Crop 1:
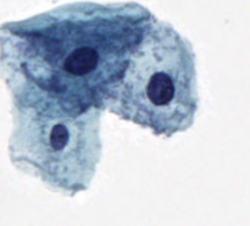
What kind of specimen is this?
Pap test, light microscopy.
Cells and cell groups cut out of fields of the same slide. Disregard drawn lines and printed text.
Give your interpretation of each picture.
Seen here: Gardnerella vaginalis (category: organism).
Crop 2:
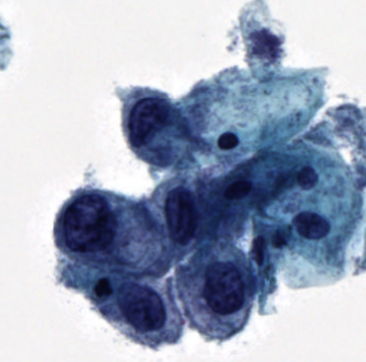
Seen here: atypical squamous cells, cannot exclude HSIL (ASC-H) (category: epithelial cell abnormality, squamous).
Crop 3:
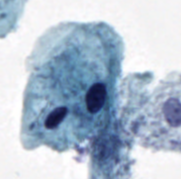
Interpretation: intermediate squamous cell(s).
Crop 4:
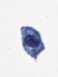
Low-grade squamous intraepithelial lesion (LSIL).